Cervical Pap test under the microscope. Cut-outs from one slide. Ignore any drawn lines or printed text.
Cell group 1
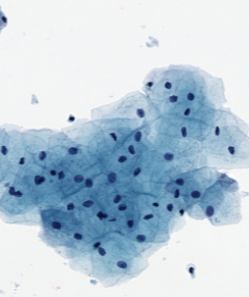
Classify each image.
Read as intermediate squamous cell(s).
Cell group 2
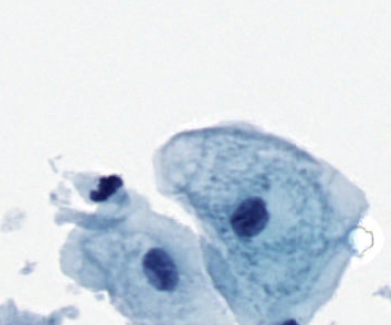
Intermediate squamous cell(s).